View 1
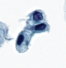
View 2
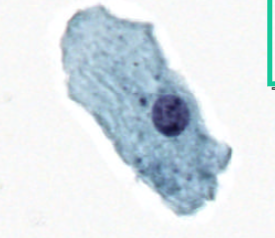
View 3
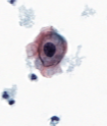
Cervical Pap test under the microscope.
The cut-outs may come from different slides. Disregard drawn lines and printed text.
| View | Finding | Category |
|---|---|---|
| 1 | low-grade squamous intraepithelial lesion (LSIL) | epithelial cell abnormality, squamous |
| 2 | intermediate squamous cell(s) | normal cellular component |
| 3 | low-grade squamous intraepithelial lesion (LSIL) | epithelial cell abnormality, squamous |